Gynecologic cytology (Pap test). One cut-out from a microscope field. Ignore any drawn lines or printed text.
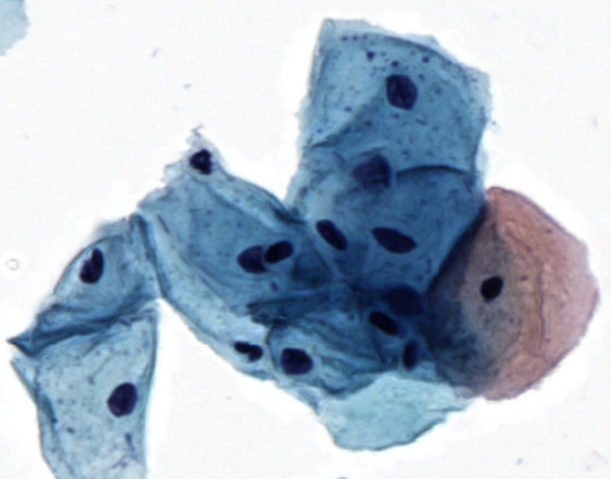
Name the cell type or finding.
The finding here is intermediate squamous cell(s).